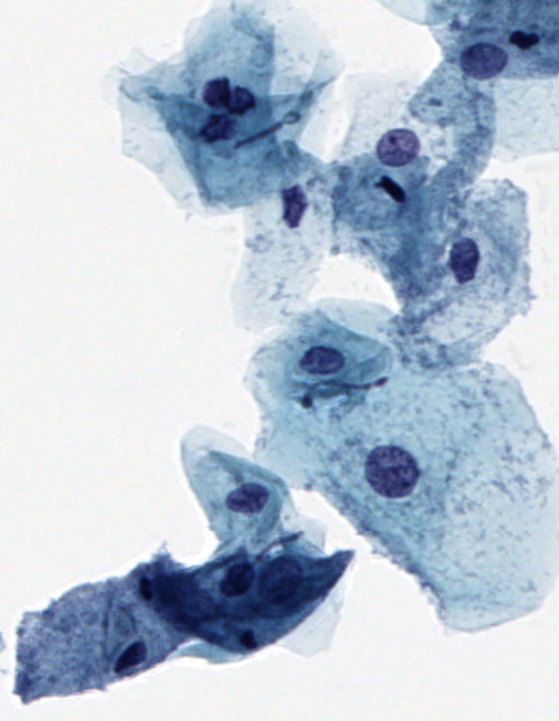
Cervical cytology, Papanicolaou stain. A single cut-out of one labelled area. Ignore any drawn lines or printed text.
{"finding": "Candida spp.", "category": "organism"}